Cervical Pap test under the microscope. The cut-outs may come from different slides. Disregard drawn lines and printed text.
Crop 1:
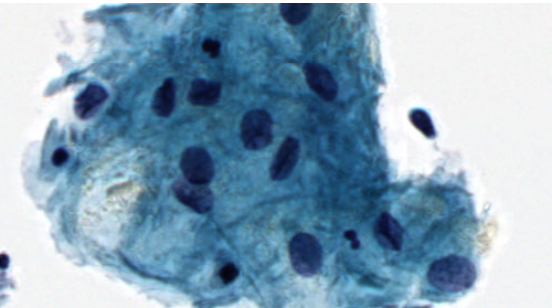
Seen here: intermediate squamous cell(s) (category: normal cellular component).
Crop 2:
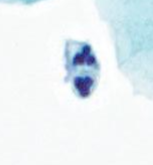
This shows polymorphonuclear neutrophil(s).
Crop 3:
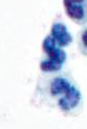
Polymorphonuclear neutrophil(s).